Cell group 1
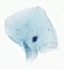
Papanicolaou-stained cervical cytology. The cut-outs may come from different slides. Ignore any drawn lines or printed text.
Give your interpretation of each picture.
Interpretation: intermediate squamous cell(s).
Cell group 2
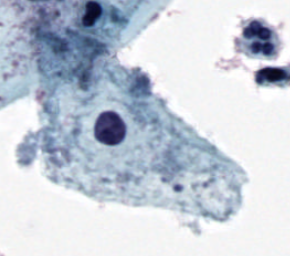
Shift in flora suggestive of bacterial vaginosis.
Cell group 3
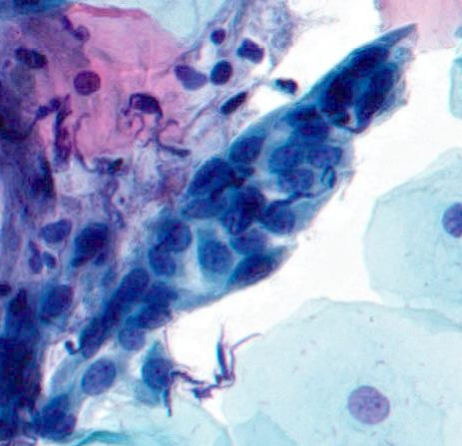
Squamous metaplasia.